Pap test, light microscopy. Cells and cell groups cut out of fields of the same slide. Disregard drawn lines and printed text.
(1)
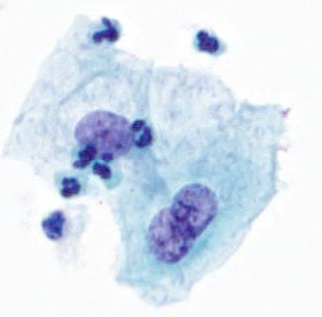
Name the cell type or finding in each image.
Seen here: LSIL (category: epithelial cell abnormality, squamous).
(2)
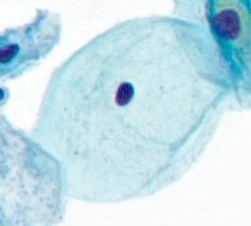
Intermediate squamous cell(s).
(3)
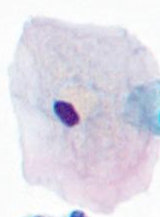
Interpretation: superficial squamous cell(s).
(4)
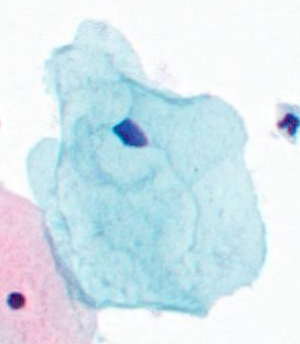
Interpretation: intermediate squamous cell(s).
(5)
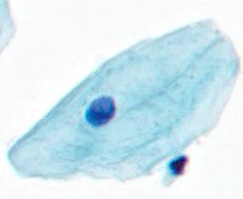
Interpretation: intermediate squamous cell(s).
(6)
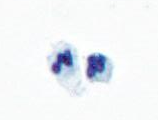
Interpretation: neutrophil(s).
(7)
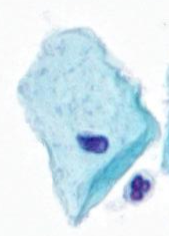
Seen here: intermediate squamous cell(s) (category: normal cellular component).
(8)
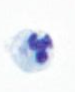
Interpretation: neutrophil(s).